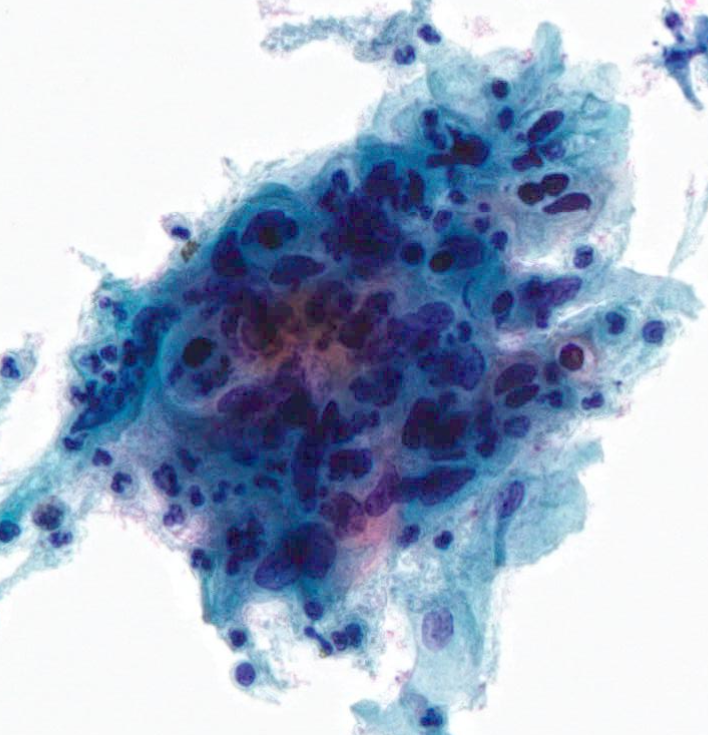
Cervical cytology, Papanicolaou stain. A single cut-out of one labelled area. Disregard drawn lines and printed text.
{"finding": "squamous cell carcinoma", "category": "epithelial cell abnormality, squamous"}